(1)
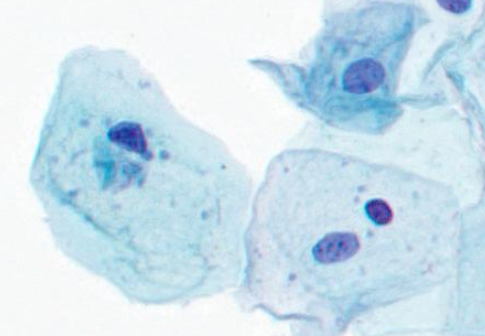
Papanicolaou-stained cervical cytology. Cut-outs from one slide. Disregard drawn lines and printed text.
Intermediate squamous cell(s). Category: normal cellular component.
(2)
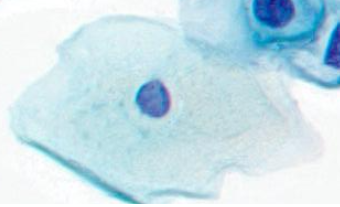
Intermediate squamous cell(s).
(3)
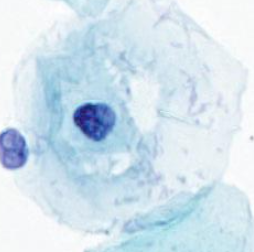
The finding here is intermediate squamous cell(s).
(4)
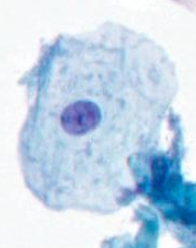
Seen here: intermediate squamous cell(s) (category: normal cellular component).
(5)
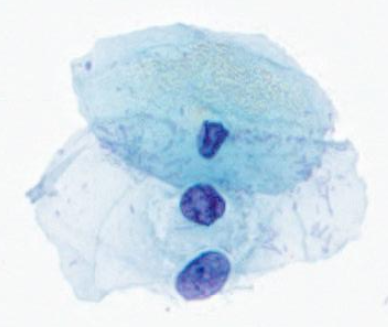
The finding here is intermediate squamous cell(s).